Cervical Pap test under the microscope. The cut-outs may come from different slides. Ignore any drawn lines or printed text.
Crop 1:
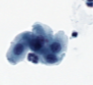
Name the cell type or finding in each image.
Parabasal cell(s).
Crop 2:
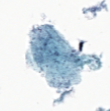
Interpretation: Gardnerella vaginalis.
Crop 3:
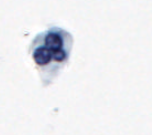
Read as neutrophil(s).
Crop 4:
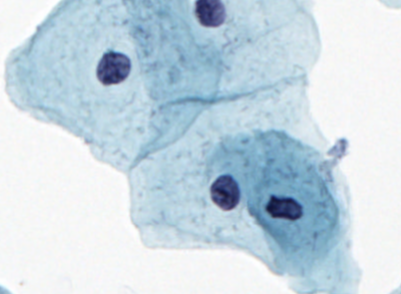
Intermediate squamous cell(s).
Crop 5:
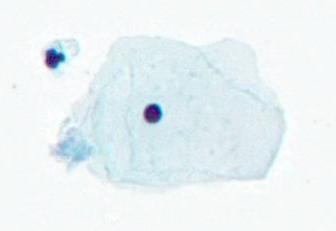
Interpretation: superficial squamous cell(s).